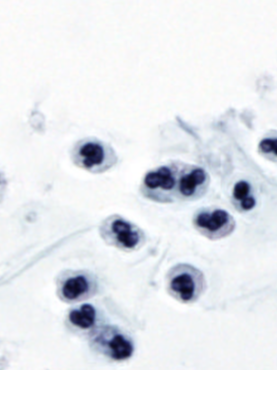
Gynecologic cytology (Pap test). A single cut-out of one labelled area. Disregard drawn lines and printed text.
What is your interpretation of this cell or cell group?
Interpretation: polymorphonuclear neutrophil(s).